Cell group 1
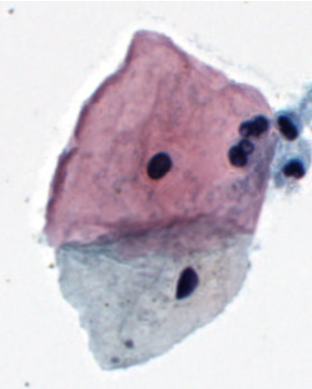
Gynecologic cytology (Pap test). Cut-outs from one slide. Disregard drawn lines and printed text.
Superficial squamous cell(s).
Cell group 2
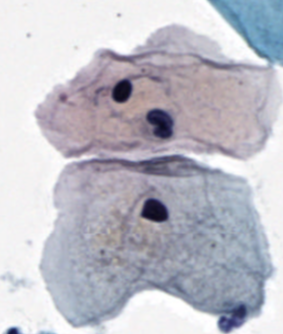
Interpretation: superficial squamous cell(s).
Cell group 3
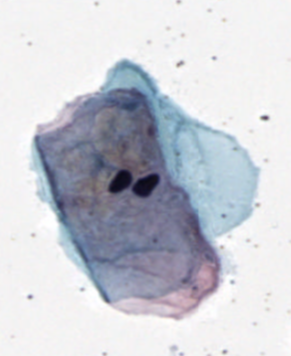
This shows superficial squamous cell(s).
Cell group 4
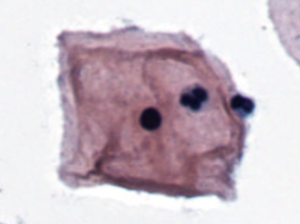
Interpretation: superficial squamous cell(s).
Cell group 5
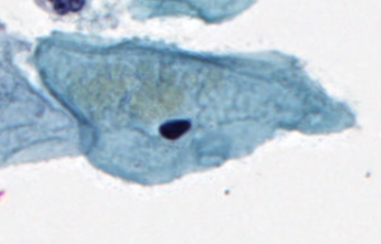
Interpretation: superficial squamous cell(s).
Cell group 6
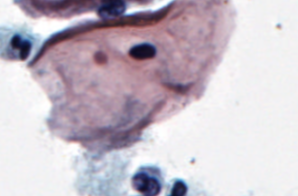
Superficial squamous cell(s). Category: normal cellular component.